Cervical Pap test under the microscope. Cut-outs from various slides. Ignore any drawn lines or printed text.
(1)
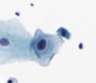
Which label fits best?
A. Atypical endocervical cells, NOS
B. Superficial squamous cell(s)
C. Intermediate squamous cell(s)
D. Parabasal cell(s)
C. Intermediate squamous cell(s)
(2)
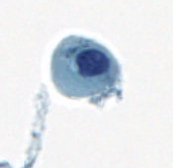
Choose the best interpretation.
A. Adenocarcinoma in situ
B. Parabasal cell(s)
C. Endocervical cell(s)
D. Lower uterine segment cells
B. Parabasal cell(s)
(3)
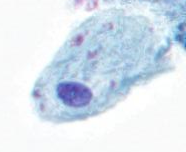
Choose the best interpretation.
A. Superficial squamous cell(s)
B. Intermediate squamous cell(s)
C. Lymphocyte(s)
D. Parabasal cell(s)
B. Intermediate squamous cell(s)